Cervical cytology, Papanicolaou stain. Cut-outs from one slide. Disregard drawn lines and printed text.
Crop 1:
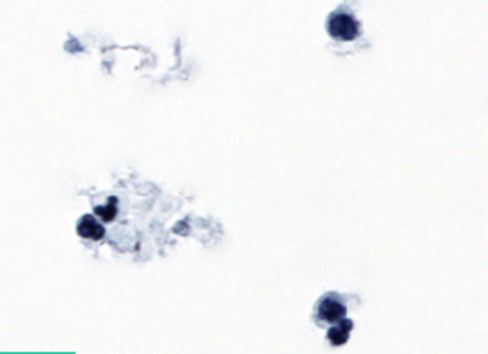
Read as neutrophil(s).
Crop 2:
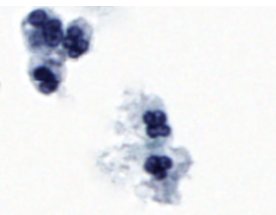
This shows neutrophil(s).
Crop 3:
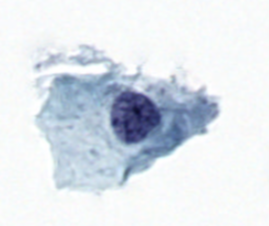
This shows ASC-US.
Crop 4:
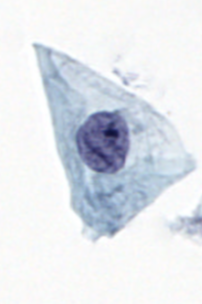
Read as ASC-US.